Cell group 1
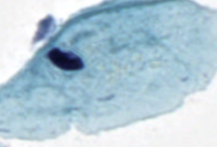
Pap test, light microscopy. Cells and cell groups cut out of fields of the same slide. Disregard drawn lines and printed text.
The finding here is superficial squamous cell(s).
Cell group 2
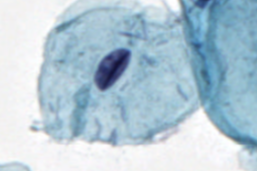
This shows intermediate squamous cell(s).
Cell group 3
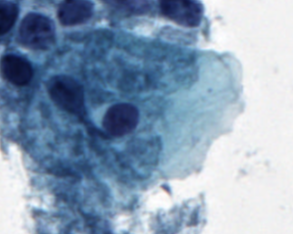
The finding here is intermediate squamous cell(s).
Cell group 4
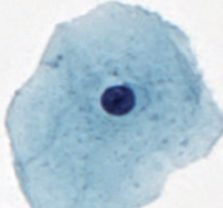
This shows intermediate squamous cell(s).
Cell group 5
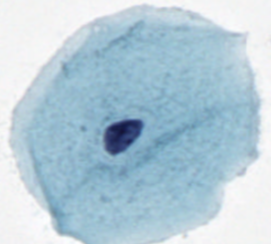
Interpretation: intermediate squamous cell(s).